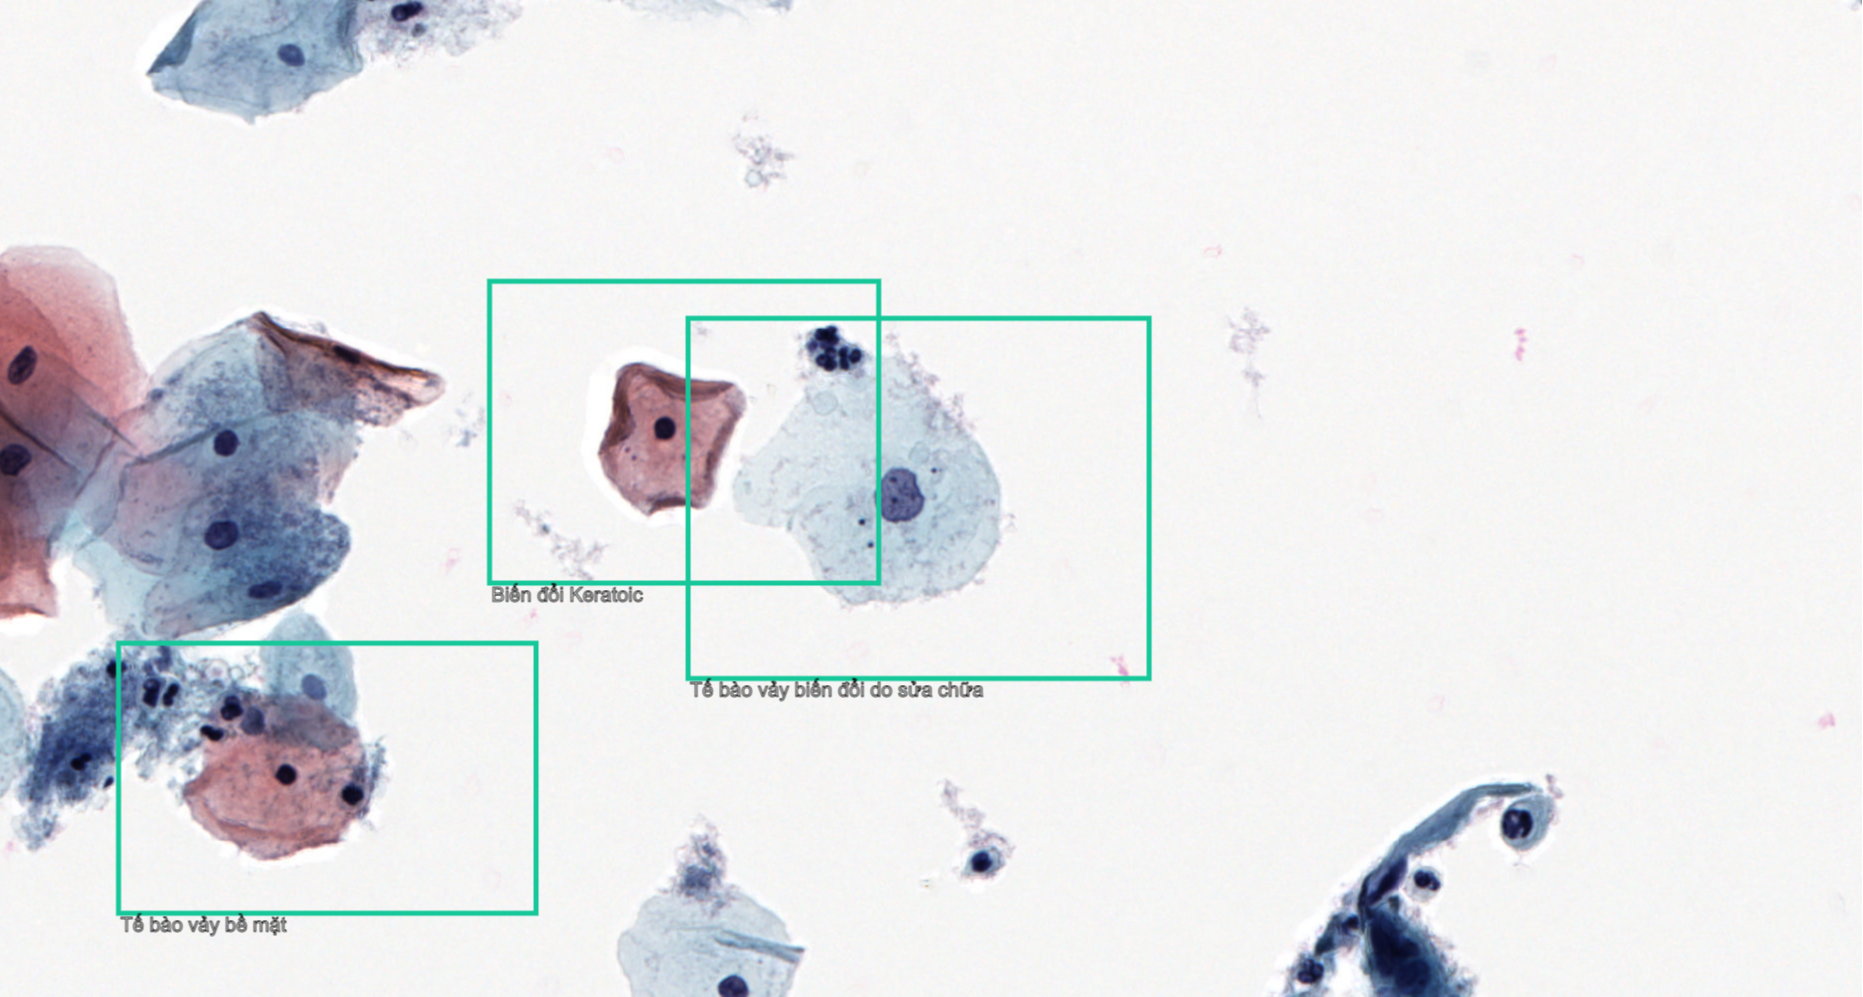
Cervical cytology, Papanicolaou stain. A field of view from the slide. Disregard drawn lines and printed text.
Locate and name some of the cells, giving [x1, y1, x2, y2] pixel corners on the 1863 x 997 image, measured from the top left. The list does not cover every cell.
1. Intermediate squamous cell(s): [46, 300, 514, 631]
2. Superficial squamous cell(s): [119, 644, 537, 914]
3. Squamous cell(s) with repair: [689, 319, 1150, 679]